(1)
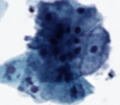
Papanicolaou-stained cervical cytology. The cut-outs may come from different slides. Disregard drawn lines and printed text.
Interpretation: Gardnerella vaginalis.
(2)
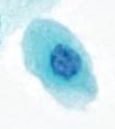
ASC-H. Category: epithelial cell abnormality, squamous.
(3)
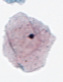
Interpretation: superficial squamous cell(s).